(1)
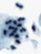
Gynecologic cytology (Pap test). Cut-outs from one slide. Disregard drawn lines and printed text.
Read as neutrophil(s).
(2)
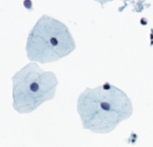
The finding here is superficial squamous cell(s).
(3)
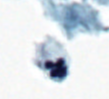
Interpretation: neutrophil(s).
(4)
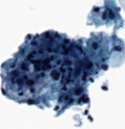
Interpretation: neutrophil(s).
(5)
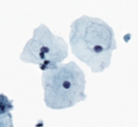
Seen here: superficial squamous cell(s) (category: normal cellular component).